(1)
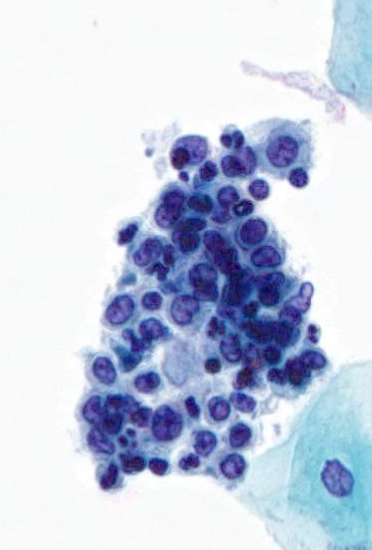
Papanicolaou-stained cervical cytology.
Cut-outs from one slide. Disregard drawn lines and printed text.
The finding here is HSIL.
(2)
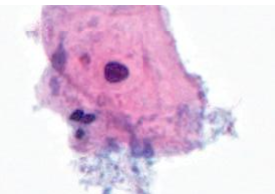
Seen here: superficial squamous cell(s) (category: normal cellular component).